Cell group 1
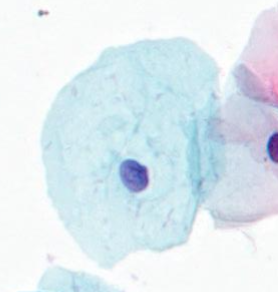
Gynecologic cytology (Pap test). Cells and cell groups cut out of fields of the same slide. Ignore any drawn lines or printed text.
Intermediate squamous cell(s). Category: normal cellular component.
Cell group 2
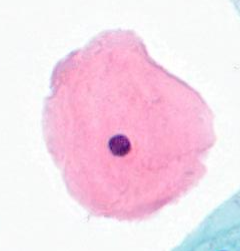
The finding here is superficial squamous cell(s).
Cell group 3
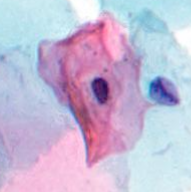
Superficial squamous cell(s). Category: normal cellular component.
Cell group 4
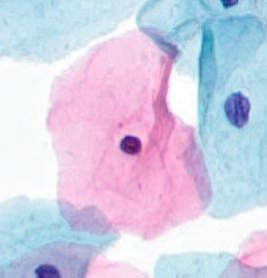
This shows superficial squamous cell(s).
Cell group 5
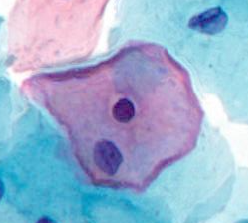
Superficial squamous cell(s). Category: normal cellular component.
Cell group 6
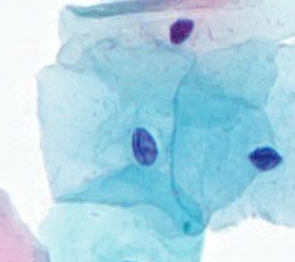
Interpretation: intermediate squamous cell(s).
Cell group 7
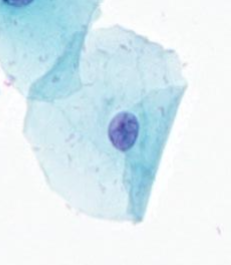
Intermediate squamous cell(s). Category: normal cellular component.
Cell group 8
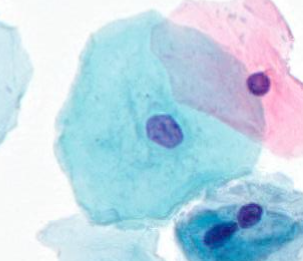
Interpretation: intermediate squamous cell(s).